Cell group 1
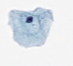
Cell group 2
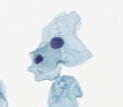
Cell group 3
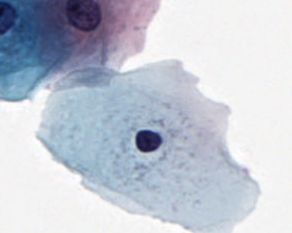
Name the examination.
Papanicolaou-stained cervical cytology.
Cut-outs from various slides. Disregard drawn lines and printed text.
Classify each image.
Cell group 1: intermediate squamous cell(s)
Cell group 2: intermediate squamous cell(s)
Cell group 3: superficial squamous cell(s)